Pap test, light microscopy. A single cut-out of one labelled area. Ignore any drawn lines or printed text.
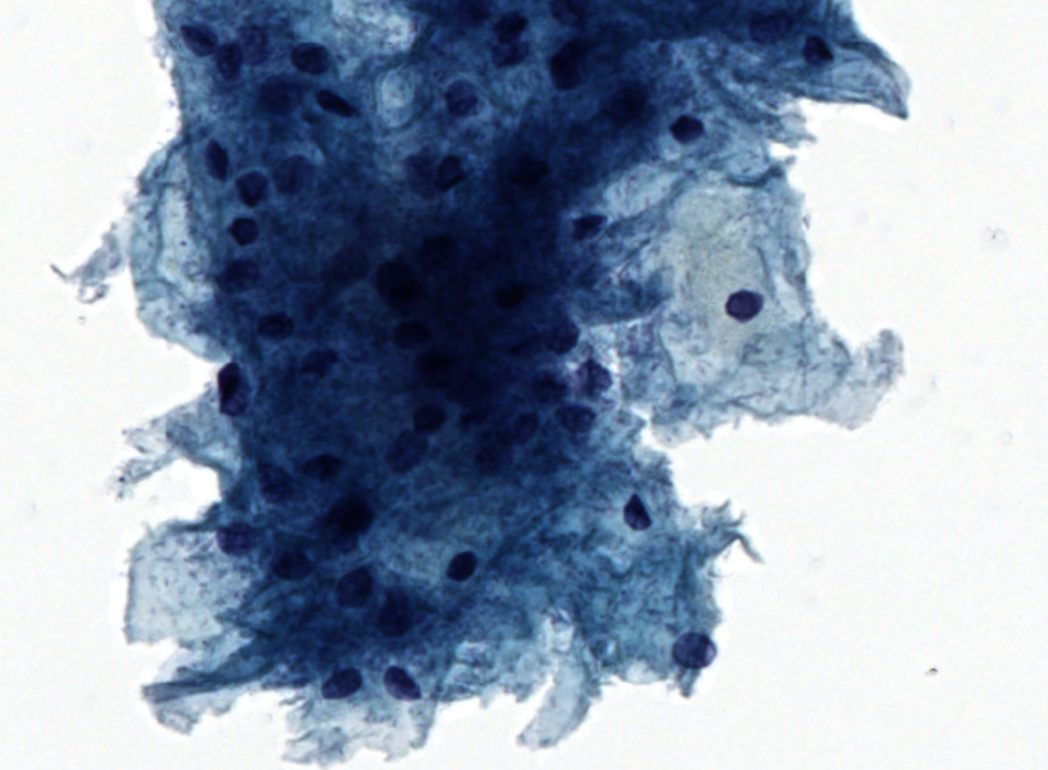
The finding here is shift in flora suggestive of bacterial vaginosis.